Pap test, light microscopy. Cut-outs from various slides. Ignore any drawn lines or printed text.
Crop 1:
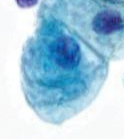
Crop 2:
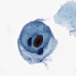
Crop 1: squamous metaplasia
Crop 2: keratotic change